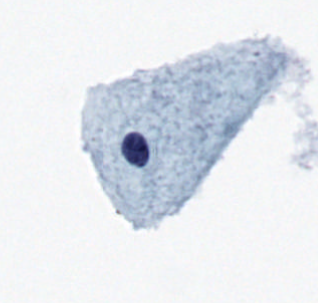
Pap test, light microscopy.
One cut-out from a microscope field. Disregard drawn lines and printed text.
This shows intermediate squamous cell(s).